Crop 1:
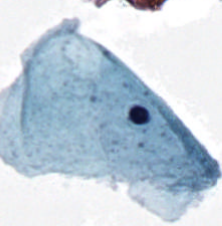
Gynecologic cytology (Pap test).
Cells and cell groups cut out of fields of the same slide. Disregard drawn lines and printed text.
Finding: superficial squamous cell(s)
Category: normal cellular component
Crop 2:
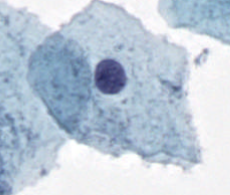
Finding: intermediate squamous cell(s)
Category: normal cellular component
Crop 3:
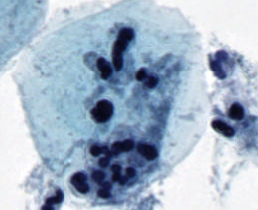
Finding: superficial squamous cell(s)
Category: normal cellular component
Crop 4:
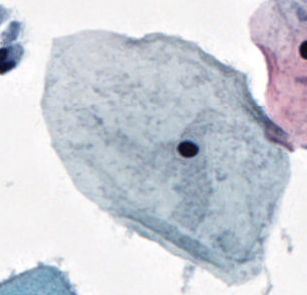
Finding: superficial squamous cell(s)
Category: normal cellular component
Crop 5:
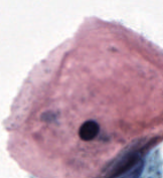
Finding: superficial squamous cell(s)
Category: normal cellular component
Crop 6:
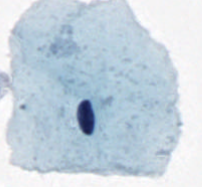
Finding: superficial squamous cell(s)
Category: normal cellular component
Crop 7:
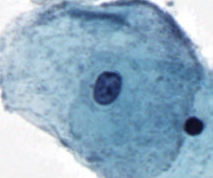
Finding: intermediate squamous cell(s)
Category: normal cellular component
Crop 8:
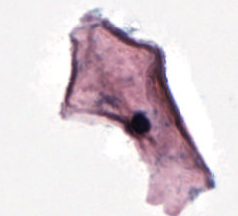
Finding: superficial squamous cell(s)
Category: normal cellular component